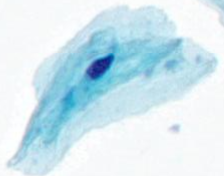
Pap test, light microscopy.
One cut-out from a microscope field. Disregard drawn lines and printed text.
{"finding": "intermediate squamous cell(s)", "category": "normal cellular component"}